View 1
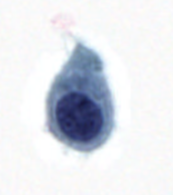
Pap test, light microscopy.
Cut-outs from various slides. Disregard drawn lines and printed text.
This shows parabasal cell(s).
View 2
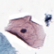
The finding here is superficial squamous cell(s).
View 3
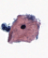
Seen here: superficial squamous cell(s) (category: normal cellular component).
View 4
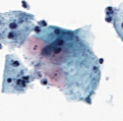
This shows Gardnerella vaginalis.
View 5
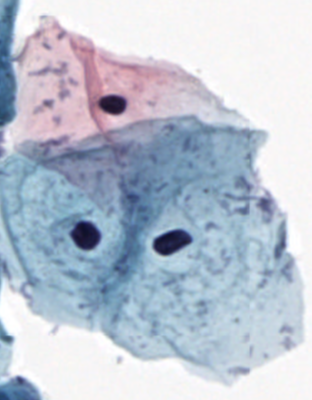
The finding here is superficial squamous cell(s).